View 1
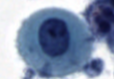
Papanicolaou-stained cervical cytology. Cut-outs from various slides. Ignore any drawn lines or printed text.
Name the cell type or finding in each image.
Parabasal cell(s).
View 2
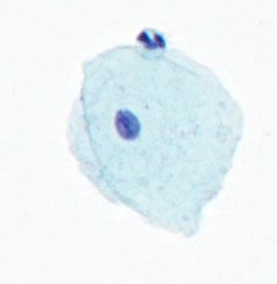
The finding here is intermediate squamous cell(s).
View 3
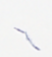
Candida spp. Category: organism.
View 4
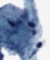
Gardnerella vaginalis. Category: organism.
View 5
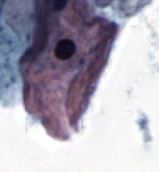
Superficial squamous cell(s).
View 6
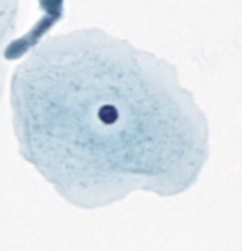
Seen here: superficial squamous cell(s) (category: normal cellular component).
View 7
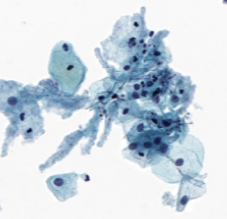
Seen here: Candida spp. (category: organism).
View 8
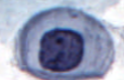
HSIL. Category: epithelial cell abnormality, squamous.